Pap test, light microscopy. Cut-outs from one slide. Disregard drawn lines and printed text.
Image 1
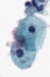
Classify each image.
Seen here: parabasal cell(s) (category: normal cellular component).
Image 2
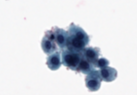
Parabasal cell(s).
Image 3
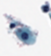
This shows parabasal cell(s).
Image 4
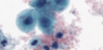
This shows parabasal cell(s).
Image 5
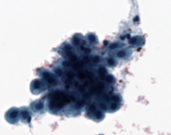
Parabasal cell(s).
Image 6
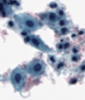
Parabasal cell(s).
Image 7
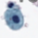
This shows parabasal cell(s).
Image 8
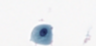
Parabasal cell(s).